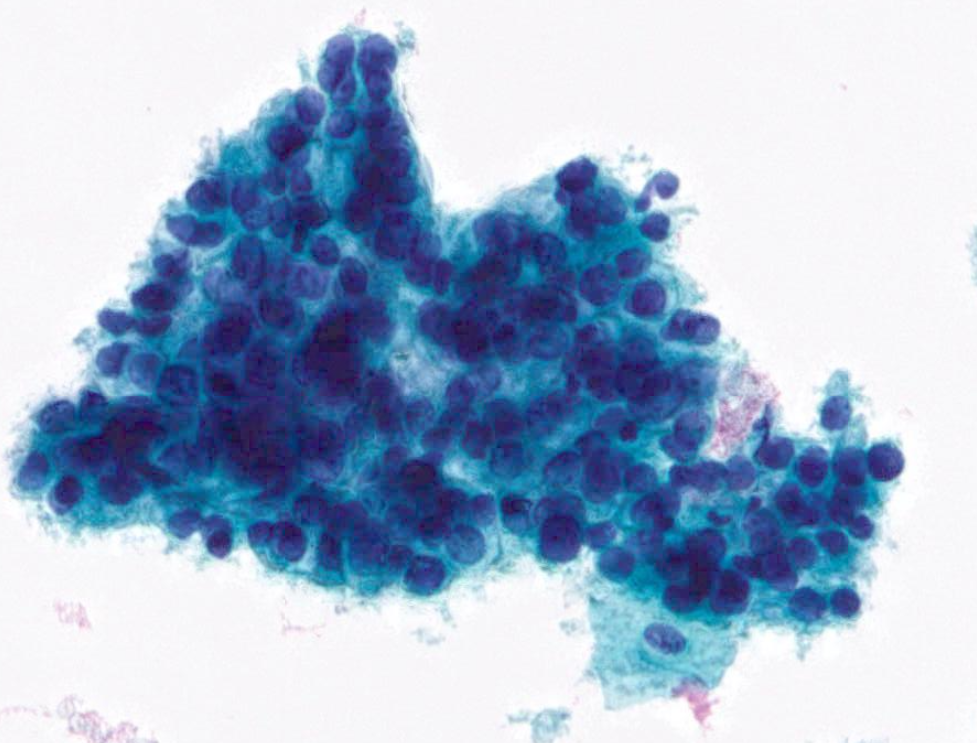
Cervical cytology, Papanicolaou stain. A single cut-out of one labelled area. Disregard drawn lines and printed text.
{"finding": "endocervical cell(s)", "category": "normal cellular component"}